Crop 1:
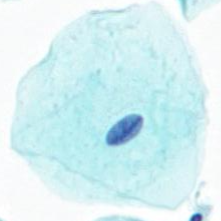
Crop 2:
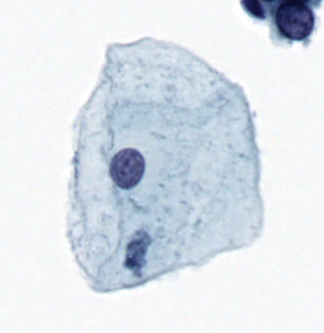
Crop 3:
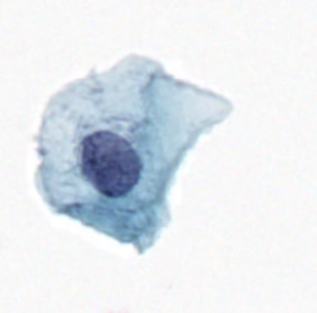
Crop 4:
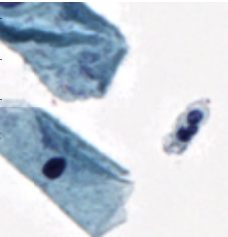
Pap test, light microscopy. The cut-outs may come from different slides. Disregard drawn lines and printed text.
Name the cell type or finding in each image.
Crop 1: intermediate squamous cell(s)
Crop 2: intermediate squamous cell(s)
Crop 3: ASC-US
Crop 4: intermediate squamous cell(s)